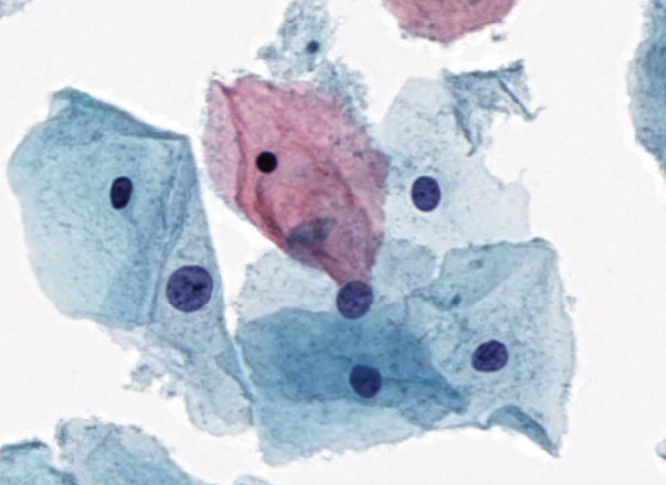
Gynecologic cytology (Pap test).
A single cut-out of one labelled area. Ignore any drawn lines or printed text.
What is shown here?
Gardnerella vaginalis. Category: organism.